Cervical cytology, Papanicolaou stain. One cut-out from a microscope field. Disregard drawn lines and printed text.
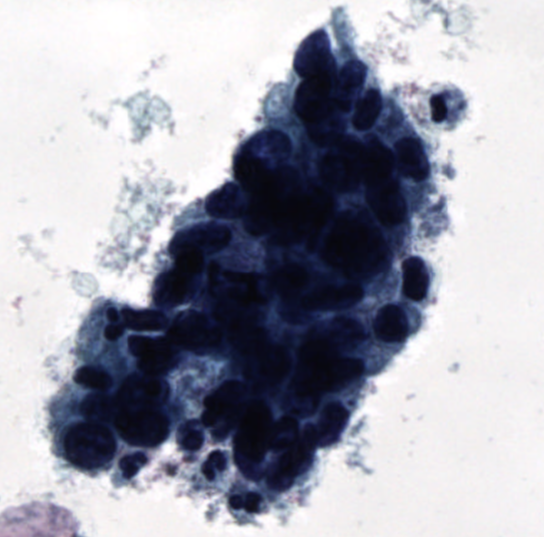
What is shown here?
The finding here is adenocarcinoma in situ.